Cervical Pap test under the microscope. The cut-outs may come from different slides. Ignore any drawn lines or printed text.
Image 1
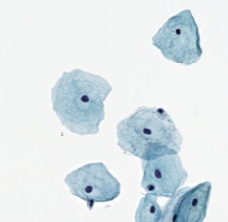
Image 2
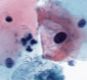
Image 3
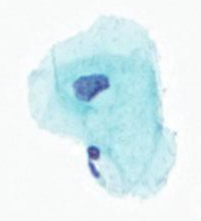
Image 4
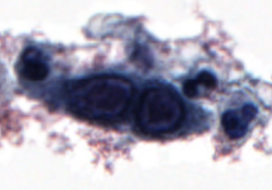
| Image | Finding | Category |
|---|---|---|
| 1 | intermediate squamous cell(s) | normal cellular component |
| 2 | low-grade squamous intraepithelial lesion (LSIL) | epithelial cell abnormality, squamous |
| 3 | intermediate squamous cell(s) | normal cellular component |
| 4 | cell(s) infected with herpes simplex virus (HSV) | organism |